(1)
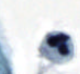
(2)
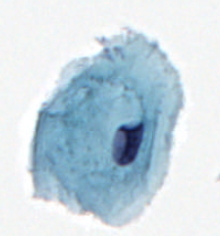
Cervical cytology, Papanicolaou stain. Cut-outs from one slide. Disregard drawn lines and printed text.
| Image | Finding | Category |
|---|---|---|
| 1 | polymorphonuclear neutrophil(s) | - |
| 2 | intermediate squamous cell(s) | normal cellular component |